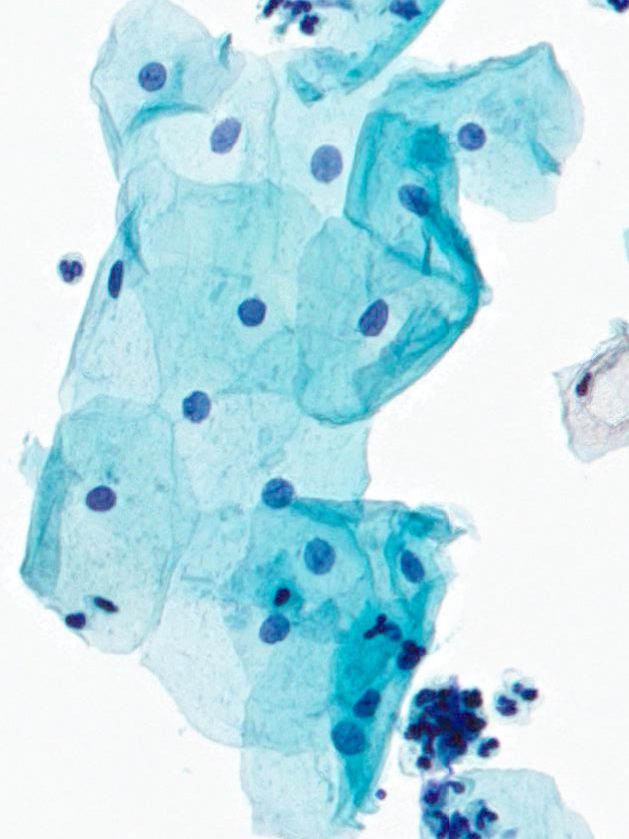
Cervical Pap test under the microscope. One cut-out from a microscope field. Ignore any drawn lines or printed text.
{"finding": "intermediate squamous cell(s)", "category": "normal cellular component"}